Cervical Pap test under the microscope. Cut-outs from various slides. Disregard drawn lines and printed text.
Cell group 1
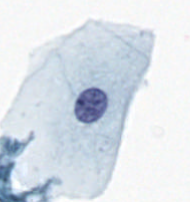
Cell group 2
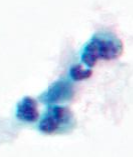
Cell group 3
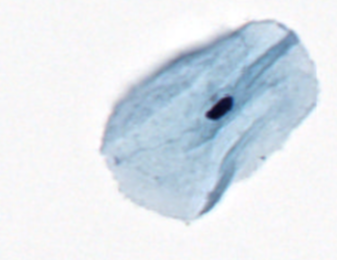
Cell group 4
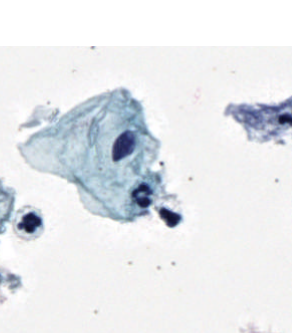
Cell group 1: intermediate squamous cell(s)
Cell group 2: neutrophil(s)
Cell group 3: superficial squamous cell(s)
Cell group 4: intermediate squamous cell(s)